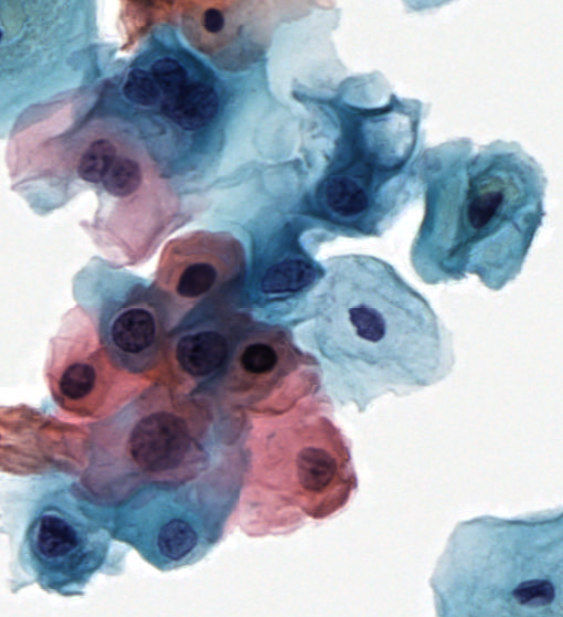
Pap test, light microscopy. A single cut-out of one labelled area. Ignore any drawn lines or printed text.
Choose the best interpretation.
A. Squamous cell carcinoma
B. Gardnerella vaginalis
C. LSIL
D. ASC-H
C. LSIL